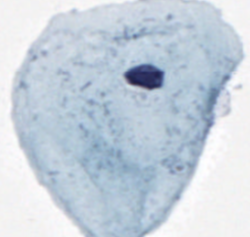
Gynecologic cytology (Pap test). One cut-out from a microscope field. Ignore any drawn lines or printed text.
Seen here: intermediate squamous cell(s) (category: normal cellular component).